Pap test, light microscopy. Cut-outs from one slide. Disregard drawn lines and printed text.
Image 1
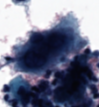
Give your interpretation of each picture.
Read as HSV-infected cell(s).
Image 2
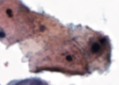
The finding here is shift in flora suggestive of bacterial vaginosis.
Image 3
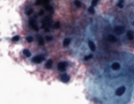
Shift in flora suggestive of bacterial vaginosis.
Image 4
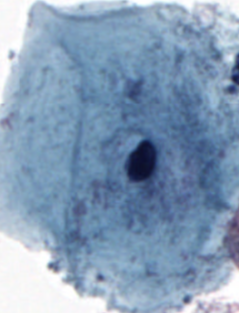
Seen here: superficial squamous cell(s) (category: normal cellular component).
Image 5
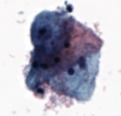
Shift in flora suggestive of bacterial vaginosis. Category: organism.
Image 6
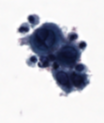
HSV-infected cell(s).